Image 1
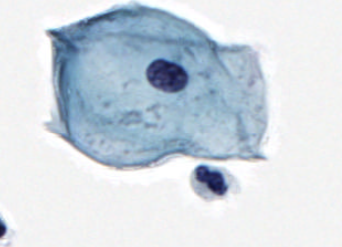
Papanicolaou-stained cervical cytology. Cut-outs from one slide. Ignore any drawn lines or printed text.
The finding here is intermediate squamous cell(s).
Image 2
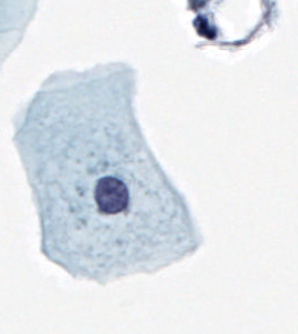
Intermediate squamous cell(s). Category: normal cellular component.